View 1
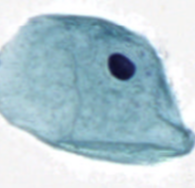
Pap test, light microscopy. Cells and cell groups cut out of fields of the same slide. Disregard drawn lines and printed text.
This shows superficial squamous cell(s).
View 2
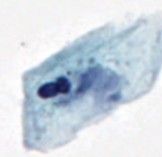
Superficial squamous cell(s).
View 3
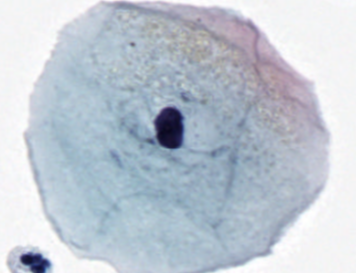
Seen here: superficial squamous cell(s) (category: normal cellular component).
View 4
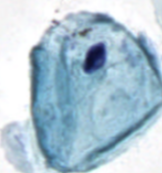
Interpretation: superficial squamous cell(s).
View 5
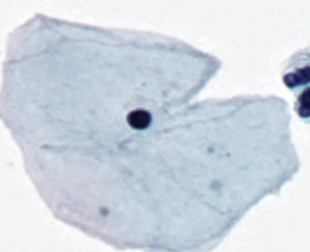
Read as superficial squamous cell(s).
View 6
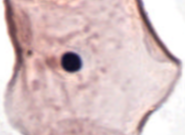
Seen here: superficial squamous cell(s) (category: normal cellular component).
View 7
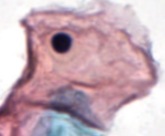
Superficial squamous cell(s).
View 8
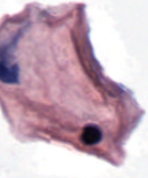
Seen here: superficial squamous cell(s) (category: normal cellular component).